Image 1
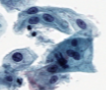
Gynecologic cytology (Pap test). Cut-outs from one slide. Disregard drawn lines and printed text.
This shows squamous metaplasia.
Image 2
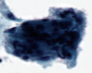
The finding here is squamous cell(s) with repair.
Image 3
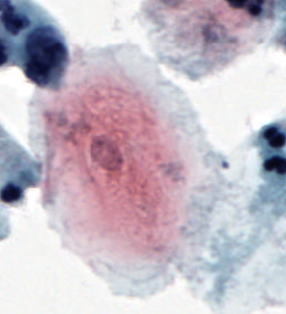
The finding here is intermediate squamous cell(s).
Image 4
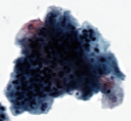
Read as neutrophil(s).
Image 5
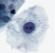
Squamous cell(s) with repair. Category: non-neoplastic finding.